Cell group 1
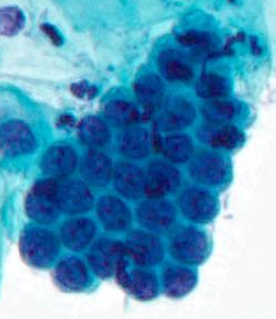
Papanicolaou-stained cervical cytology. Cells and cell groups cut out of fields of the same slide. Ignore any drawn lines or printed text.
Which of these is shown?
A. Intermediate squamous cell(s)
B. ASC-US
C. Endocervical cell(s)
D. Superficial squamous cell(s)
C. Endocervical cell(s)
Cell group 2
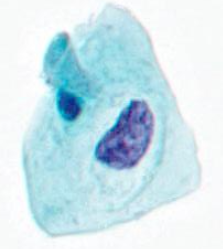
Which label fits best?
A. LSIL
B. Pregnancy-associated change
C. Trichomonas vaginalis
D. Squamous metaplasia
A. LSIL